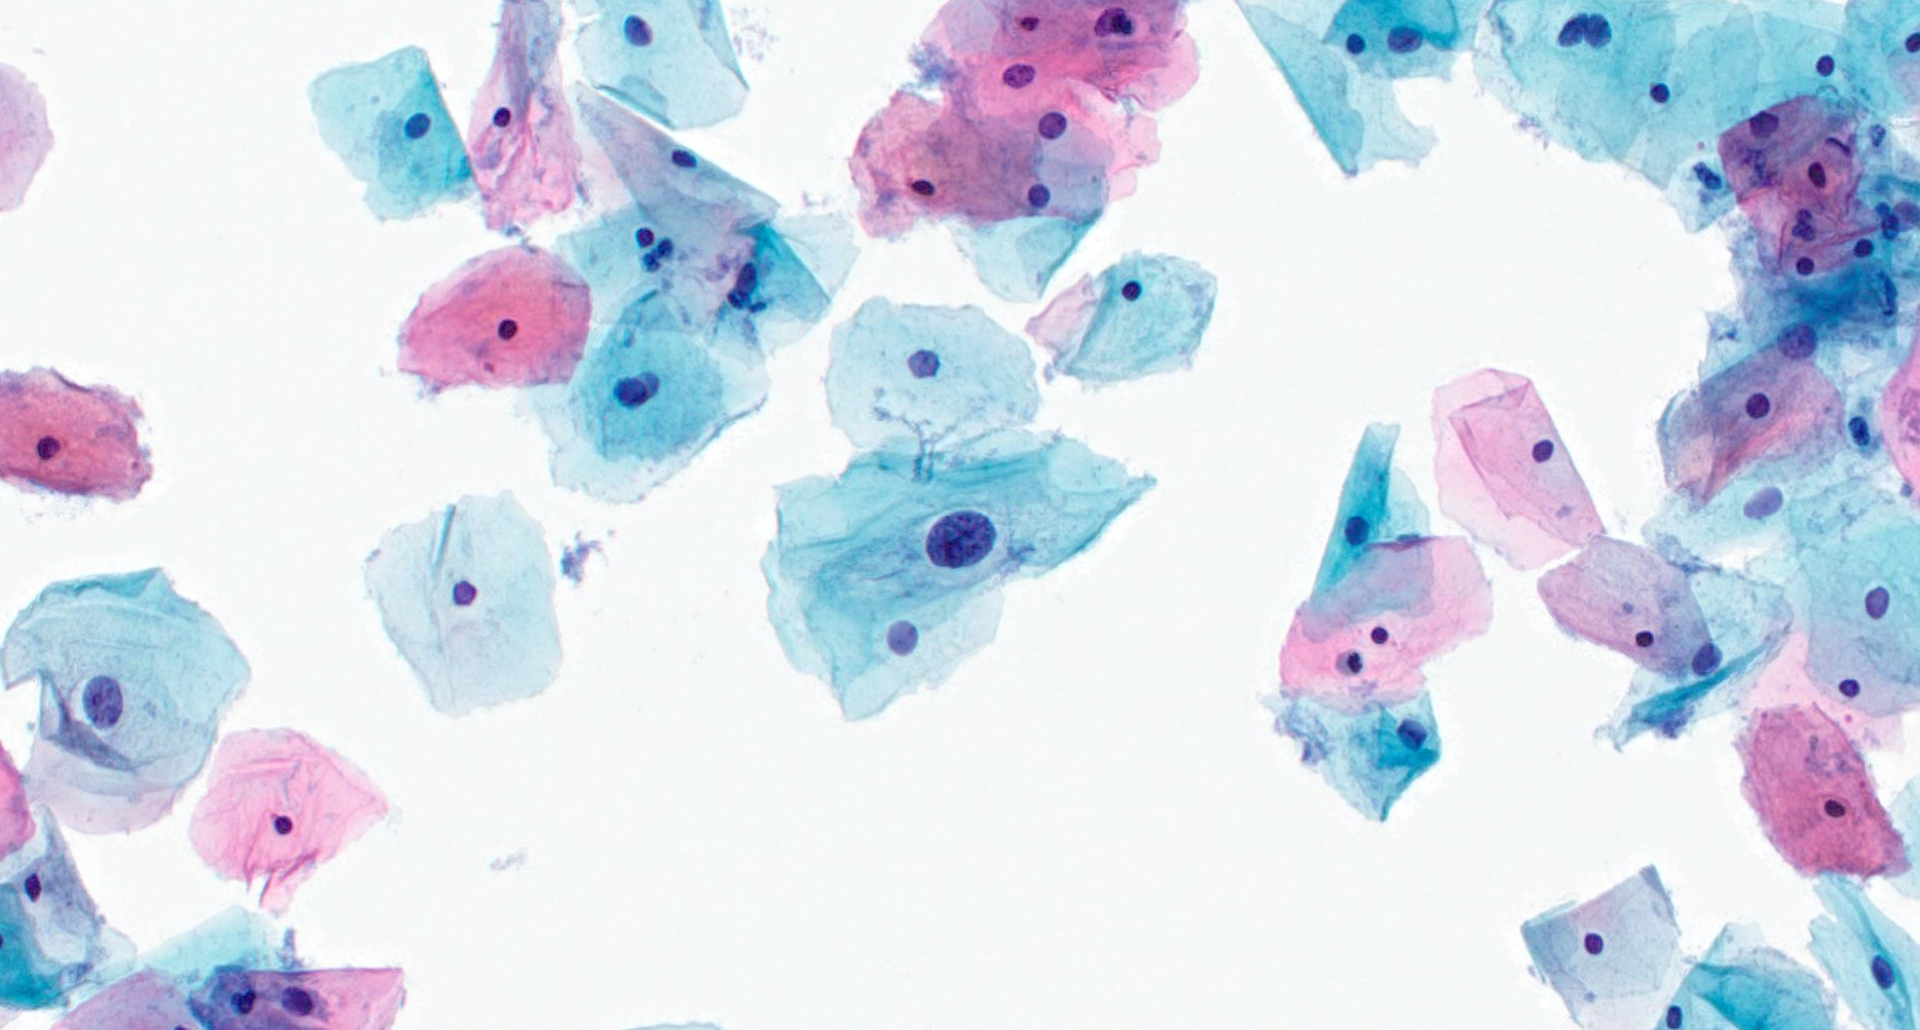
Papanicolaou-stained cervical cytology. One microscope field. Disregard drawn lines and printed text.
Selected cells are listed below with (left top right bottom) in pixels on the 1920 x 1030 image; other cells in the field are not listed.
1. Intermediate squamous cell(s): (0 564 246 846)
2. Intermediate squamous cell(s): (293 36 505 232)
3. Intermediate squamous cell(s): (336 476 598 735)
4. Superficial squamous cell(s): (381 243 598 394)
5. Atypical squamous cells of undetermined significance (ASC-US): (751 428 1166 728)
6. Superficial squamous cell(s): (1017 241 1227 390)